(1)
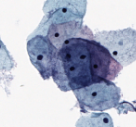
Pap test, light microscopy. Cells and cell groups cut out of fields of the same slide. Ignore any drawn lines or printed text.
This shows Gardnerella vaginalis.
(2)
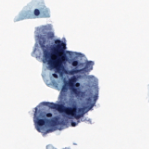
Gardnerella vaginalis.
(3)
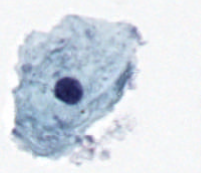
Intermediate squamous cell(s). Category: normal cellular component.
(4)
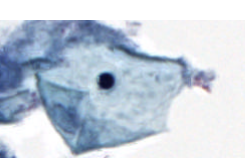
Superficial squamous cell(s). Category: normal cellular component.
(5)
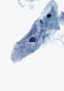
Gardnerella vaginalis. Category: organism.
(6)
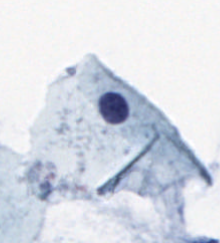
Read as intermediate squamous cell(s).
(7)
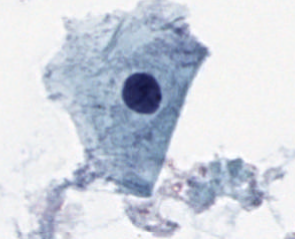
Read as Gardnerella vaginalis.
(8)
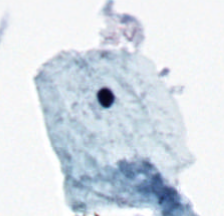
The finding here is superficial squamous cell(s).